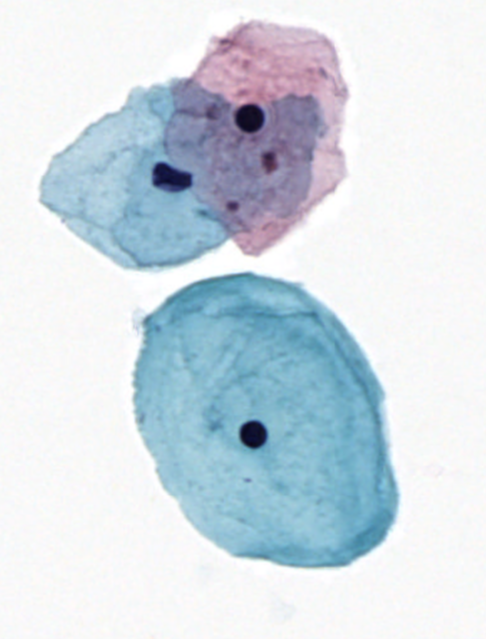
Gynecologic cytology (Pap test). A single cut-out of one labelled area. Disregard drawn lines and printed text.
This shows superficial squamous cell(s).